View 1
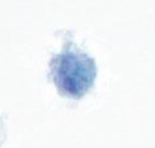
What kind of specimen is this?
Cervical cytology, Papanicolaou stain.
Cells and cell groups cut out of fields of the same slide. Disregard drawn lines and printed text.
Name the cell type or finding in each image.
Seen here: Trichomonas vaginalis (category: organism).
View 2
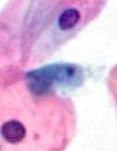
Seen here: Trichomonas vaginalis (category: organism).
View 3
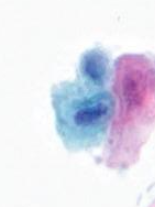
Trichomonas vaginalis. Category: organism.
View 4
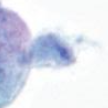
Trichomonas vaginalis. Category: organism.